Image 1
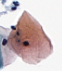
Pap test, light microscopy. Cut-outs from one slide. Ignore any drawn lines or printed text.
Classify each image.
Superficial squamous cell(s). Category: normal cellular component.
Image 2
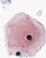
Read as superficial squamous cell(s).